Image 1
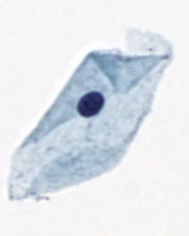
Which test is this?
Pap test, light microscopy.
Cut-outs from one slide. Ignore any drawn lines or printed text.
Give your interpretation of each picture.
Seen here: superficial squamous cell(s) (category: normal cellular component).
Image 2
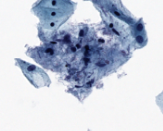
Interpretation: shift in flora suggestive of bacterial vaginosis.
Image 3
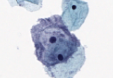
Shift in flora suggestive of bacterial vaginosis.
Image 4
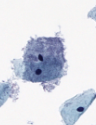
Interpretation: shift in flora suggestive of bacterial vaginosis.
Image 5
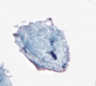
Shift in flora suggestive of bacterial vaginosis.